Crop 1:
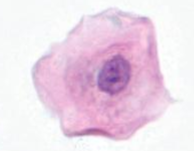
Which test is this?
Cervical cytology, Papanicolaou stain.
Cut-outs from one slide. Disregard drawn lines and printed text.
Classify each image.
Seen here: keratotic change (category: non-neoplastic finding).
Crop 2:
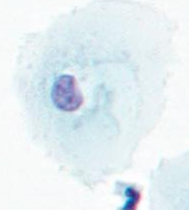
Read as intermediate squamous cell(s).
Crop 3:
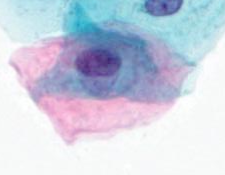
The finding here is keratotic change.
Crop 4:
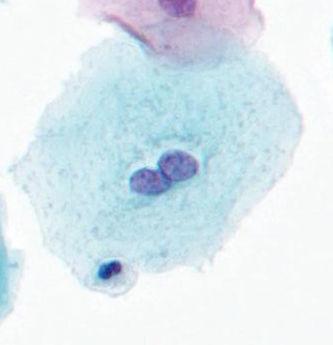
This shows intermediate squamous cell(s).
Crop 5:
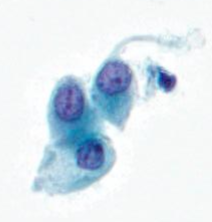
Read as squamous metaplasia.
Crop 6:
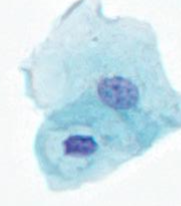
Interpretation: intermediate squamous cell(s).